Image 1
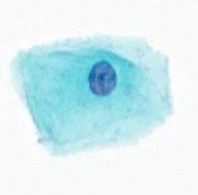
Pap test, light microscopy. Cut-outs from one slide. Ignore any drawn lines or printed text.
Intermediate squamous cell(s). Category: normal cellular component.
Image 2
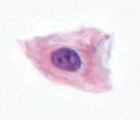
Keratotic change. Category: non-neoplastic finding.
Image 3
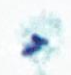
Neutrophil(s).
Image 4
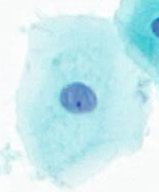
Seen here: intermediate squamous cell(s) (category: normal cellular component).
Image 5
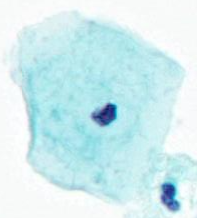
The finding here is superficial squamous cell(s).
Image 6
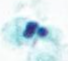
Neutrophil(s).
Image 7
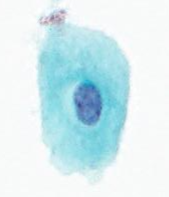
Interpretation: intermediate squamous cell(s).
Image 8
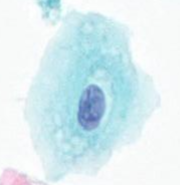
Interpretation: intermediate squamous cell(s).